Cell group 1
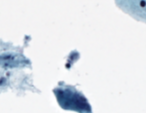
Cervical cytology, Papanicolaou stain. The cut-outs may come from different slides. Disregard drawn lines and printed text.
Trichomonas vaginalis.
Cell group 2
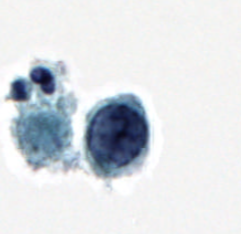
HSV-infected cell(s).
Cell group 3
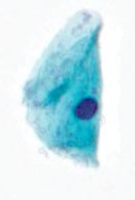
Read as intermediate squamous cell(s).
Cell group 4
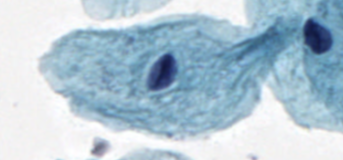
Intermediate squamous cell(s). Category: normal cellular component.
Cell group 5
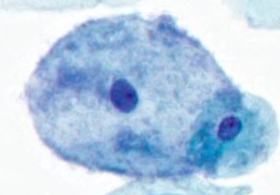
Shift in flora suggestive of bacterial vaginosis.
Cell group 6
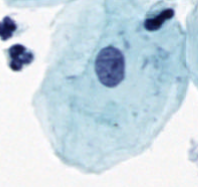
Intermediate squamous cell(s). Category: normal cellular component.